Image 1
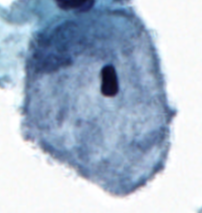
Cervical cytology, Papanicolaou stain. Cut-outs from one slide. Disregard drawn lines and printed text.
Superficial squamous cell(s). Category: normal cellular component.
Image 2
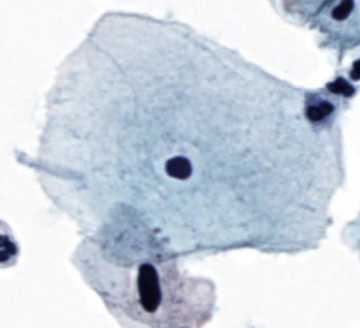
This shows superficial squamous cell(s).